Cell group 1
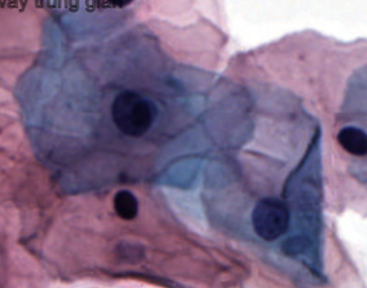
Pap test, light microscopy.
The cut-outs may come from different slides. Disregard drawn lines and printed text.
{"finding": "intermediate squamous cell(s)", "category": "normal cellular component"}
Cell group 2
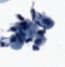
{"finding": "squamous metaplasia", "category": "non-neoplastic finding"}
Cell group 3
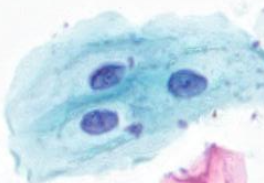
{"finding": "intermediate squamous cell(s)", "category": "normal cellular component"}
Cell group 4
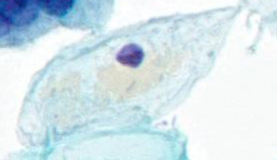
{"finding": "superficial squamous cell(s)", "category": "normal cellular component"}